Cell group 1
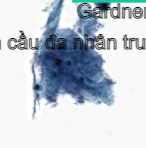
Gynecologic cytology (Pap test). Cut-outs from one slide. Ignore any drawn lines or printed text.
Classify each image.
Read as Gardnerella vaginalis (shift in flora suggestive of bacterial vaginosis).
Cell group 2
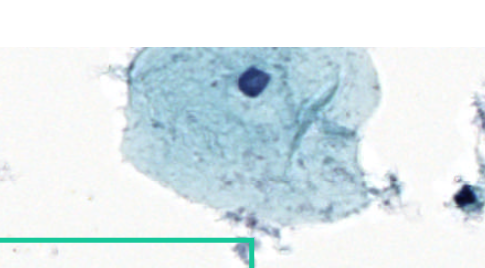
The finding here is intermediate squamous cell(s).